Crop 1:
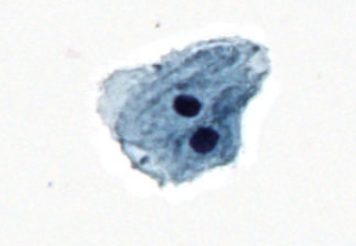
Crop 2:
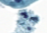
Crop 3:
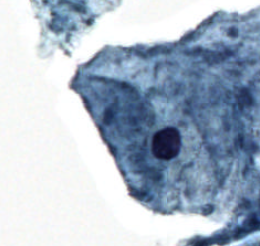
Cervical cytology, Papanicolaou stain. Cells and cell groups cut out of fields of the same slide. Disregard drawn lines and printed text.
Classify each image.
Crop 1: intermediate squamous cell(s)
Crop 2: polymorphonuclear neutrophil(s)
Crop 3: intermediate squamous cell(s)